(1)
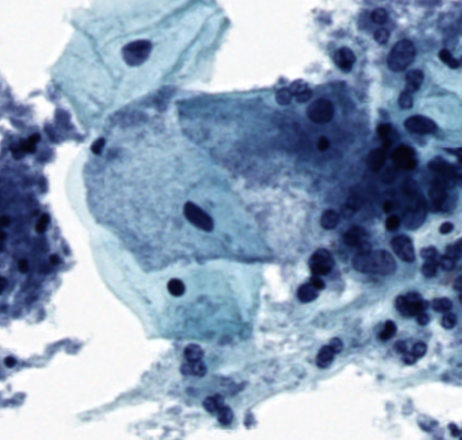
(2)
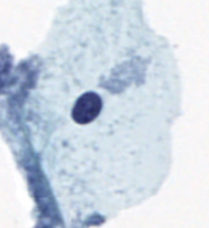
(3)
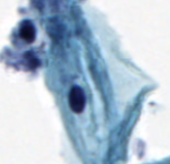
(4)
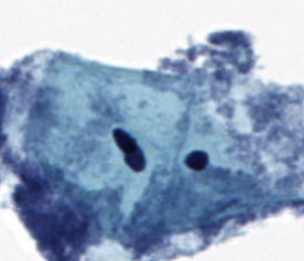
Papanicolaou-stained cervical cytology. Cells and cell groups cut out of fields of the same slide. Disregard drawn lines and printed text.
Image 1: Gardnerella vaginalis (shift in flora suggestive of bacterial vaginosis)
Image 2: intermediate squamous cell(s)
Image 3: superficial squamous cell(s)
Image 4: Gardnerella vaginalis (shift in flora suggestive of bacterial vaginosis)